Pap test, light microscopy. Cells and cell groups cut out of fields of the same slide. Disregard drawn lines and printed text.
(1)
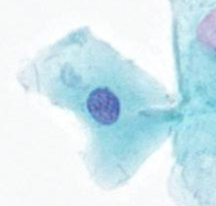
Interpretation: intermediate squamous cell(s).
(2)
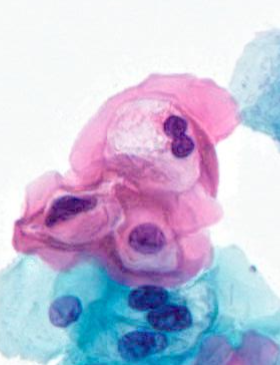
Seen here: low-grade squamous intraepithelial lesion (LSIL) (category: epithelial cell abnormality, squamous).
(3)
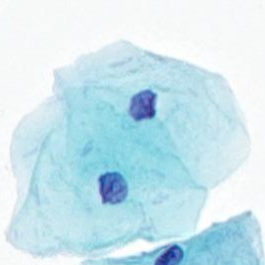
The finding here is intermediate squamous cell(s).
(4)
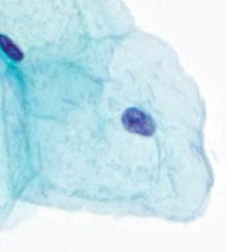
Seen here: intermediate squamous cell(s) (category: normal cellular component).
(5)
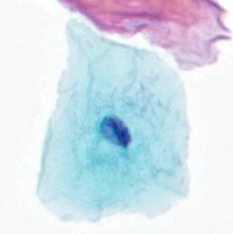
Intermediate squamous cell(s).
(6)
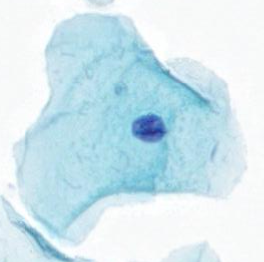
This shows intermediate squamous cell(s).
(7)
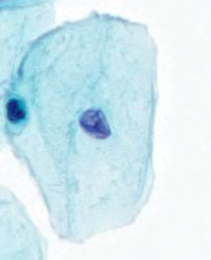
The finding here is intermediate squamous cell(s).
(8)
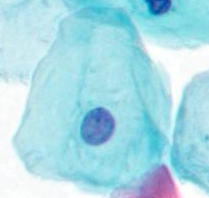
The finding here is intermediate squamous cell(s).